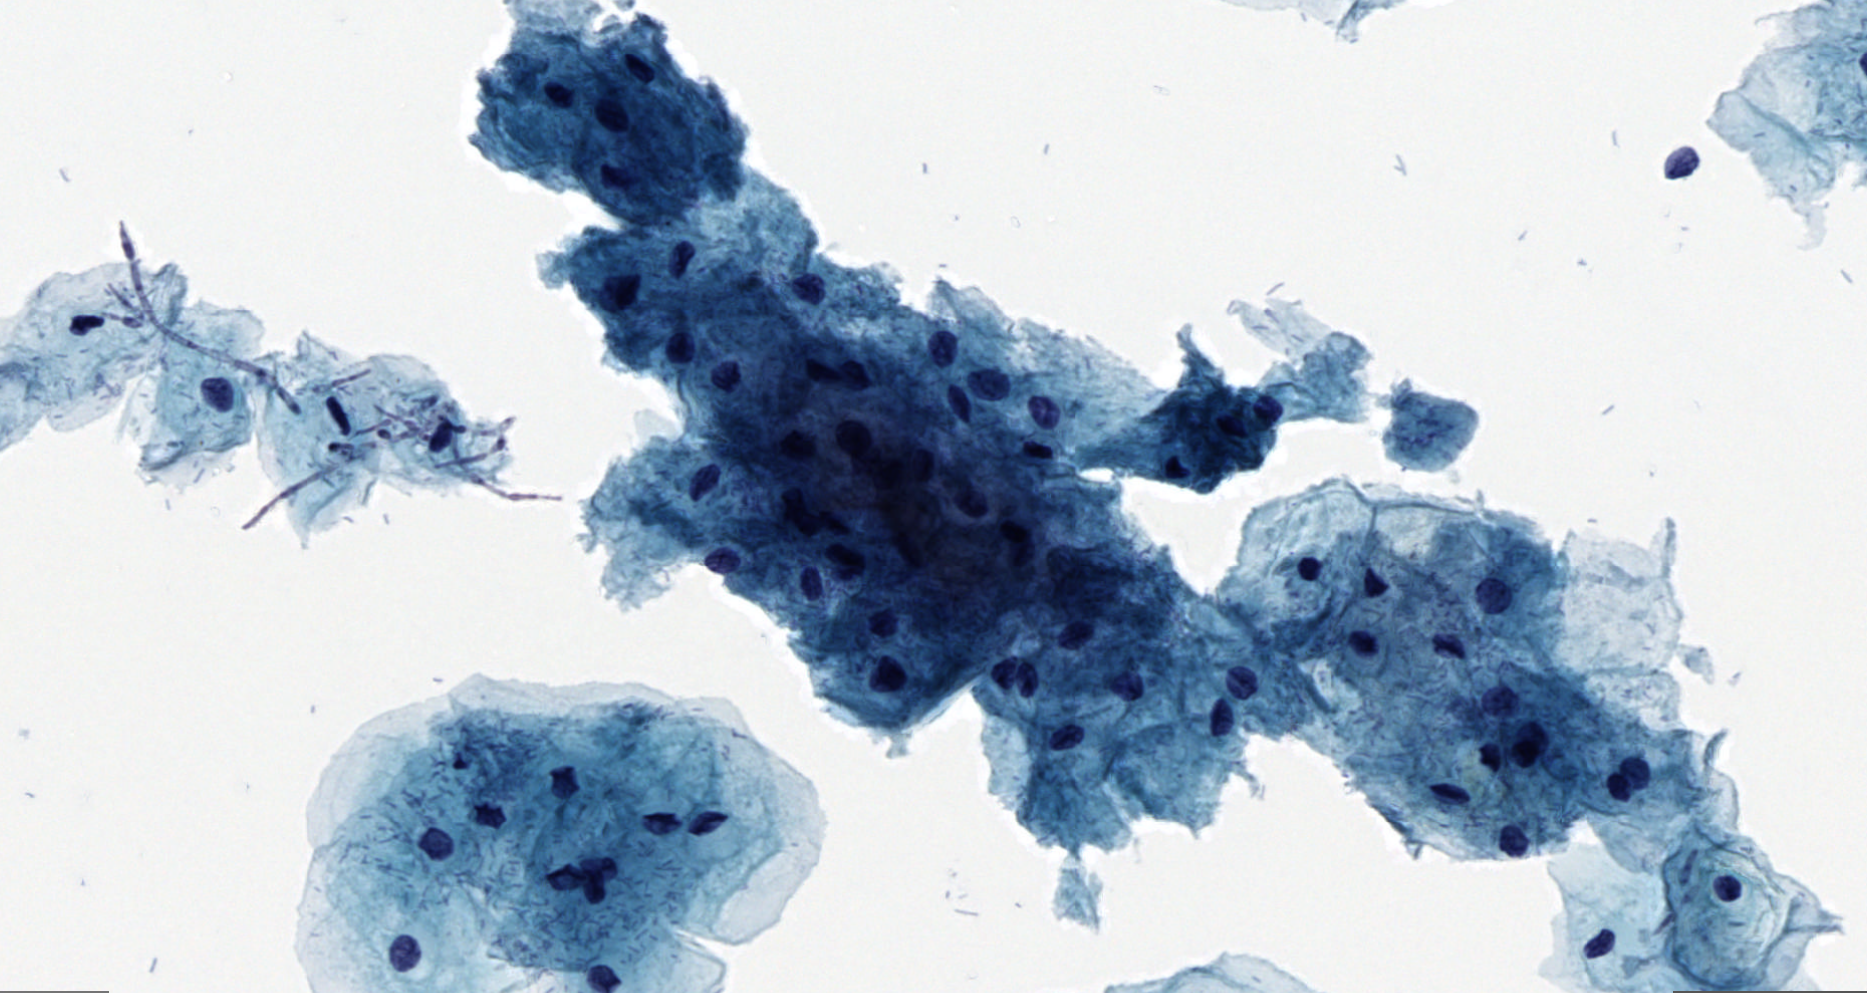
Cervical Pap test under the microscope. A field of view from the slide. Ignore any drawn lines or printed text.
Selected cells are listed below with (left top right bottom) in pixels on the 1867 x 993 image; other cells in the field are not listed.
Fungal organisms morphologically consistent with Candida spp. at (22 160 600 603)
Fungal organisms morphologically consistent with Candida spp. at (1634 809 1767 941)